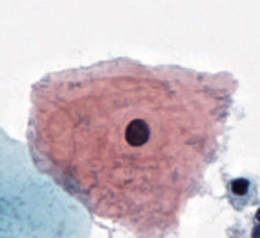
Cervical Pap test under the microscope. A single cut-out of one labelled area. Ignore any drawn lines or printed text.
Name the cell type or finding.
The finding here is superficial squamous cell(s).